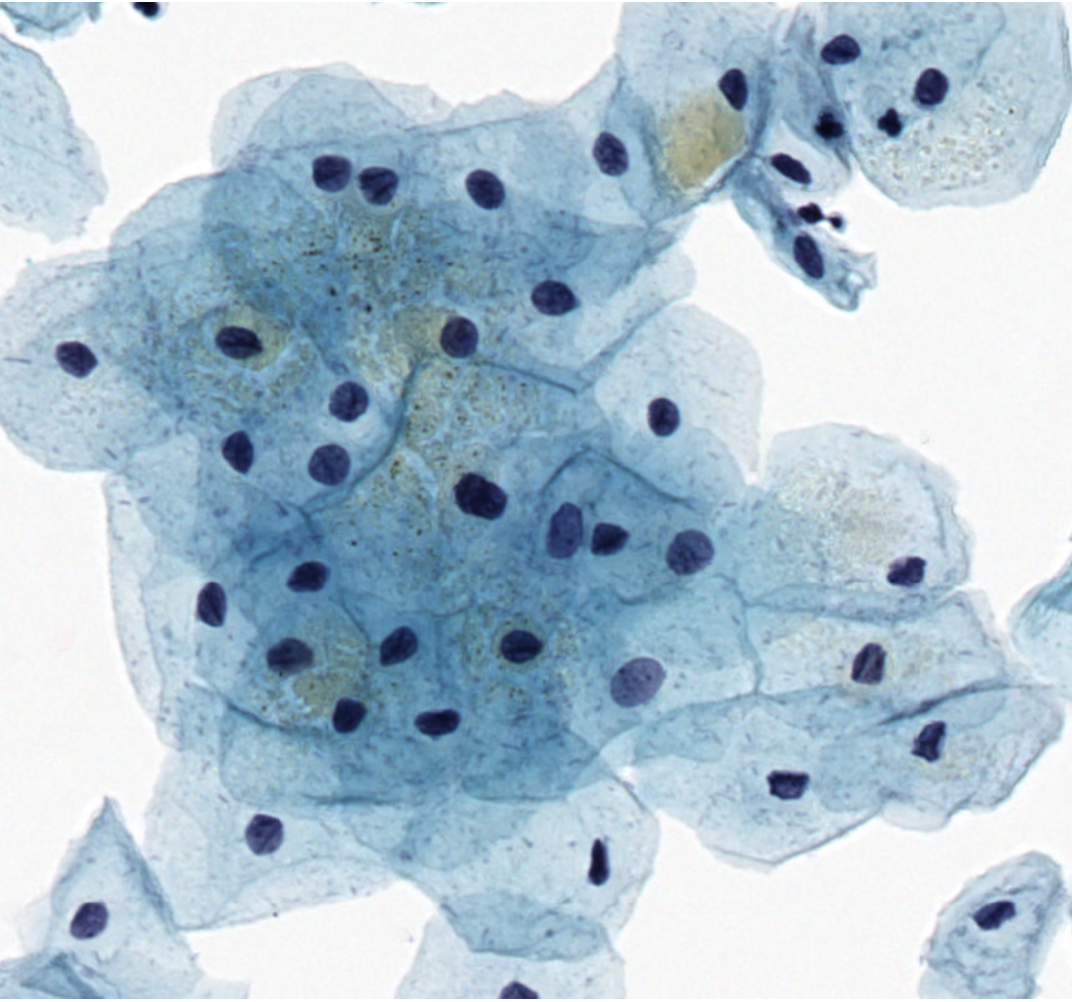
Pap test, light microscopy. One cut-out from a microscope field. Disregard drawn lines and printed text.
{"finding": "intermediate squamous cell(s)", "category": "normal cellular component"}